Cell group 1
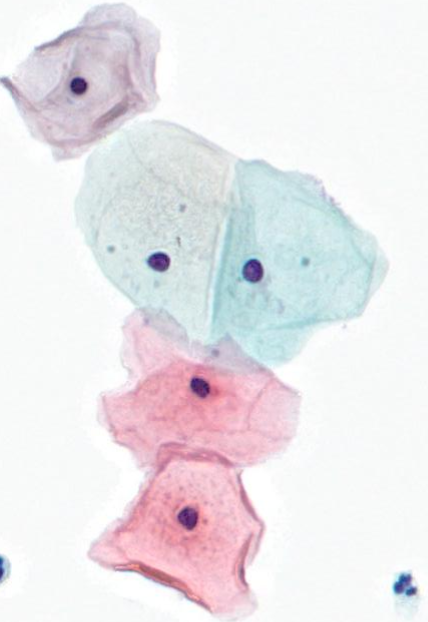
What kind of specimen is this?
Pap test, light microscopy.
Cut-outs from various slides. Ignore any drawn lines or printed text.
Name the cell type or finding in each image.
Interpretation: superficial squamous cell(s).
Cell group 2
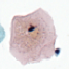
Read as superficial squamous cell(s).
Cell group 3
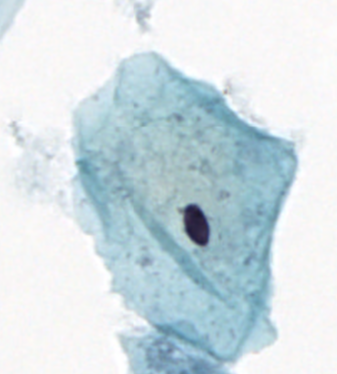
Interpretation: superficial squamous cell(s).
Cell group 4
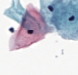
Seen here: superficial squamous cell(s) (category: normal cellular component).